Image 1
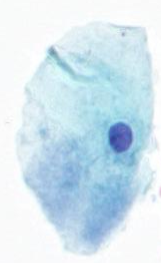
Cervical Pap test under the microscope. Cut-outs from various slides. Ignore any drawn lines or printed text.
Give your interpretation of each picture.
This shows intermediate squamous cell(s).
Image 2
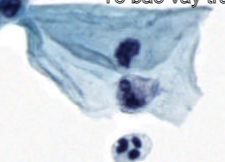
Read as intermediate squamous cell(s).
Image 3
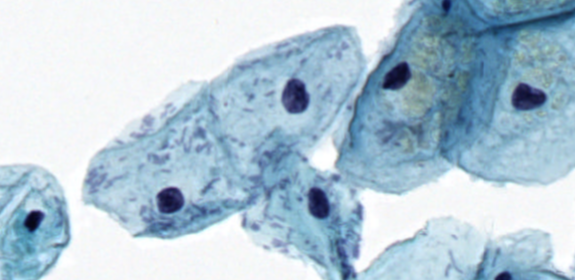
Seen here: intermediate squamous cell(s) (category: normal cellular component).
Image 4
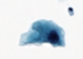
LSIL.